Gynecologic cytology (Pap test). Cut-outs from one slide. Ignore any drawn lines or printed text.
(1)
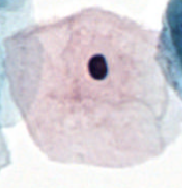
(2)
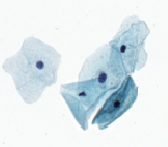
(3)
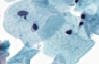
Image 1: superficial squamous cell(s)
Image 2: intermediate squamous cell(s)
Image 3: superficial squamous cell(s)